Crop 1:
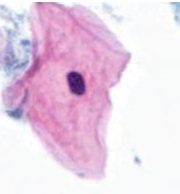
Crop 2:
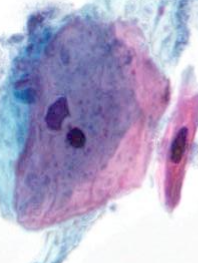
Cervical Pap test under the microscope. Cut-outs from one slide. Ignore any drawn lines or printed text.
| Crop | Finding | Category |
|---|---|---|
| 1 | superficial squamous cell(s) | normal cellular component |
| 2 | superficial squamous cell(s) | normal cellular component |